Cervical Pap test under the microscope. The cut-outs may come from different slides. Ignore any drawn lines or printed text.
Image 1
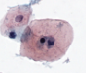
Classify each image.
Superficial squamous cell(s). Category: normal cellular component.
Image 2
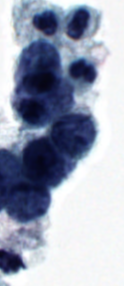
Endometrial cells.
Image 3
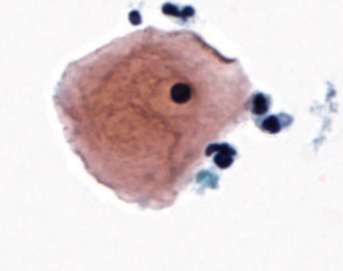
The finding here is superficial squamous cell(s).
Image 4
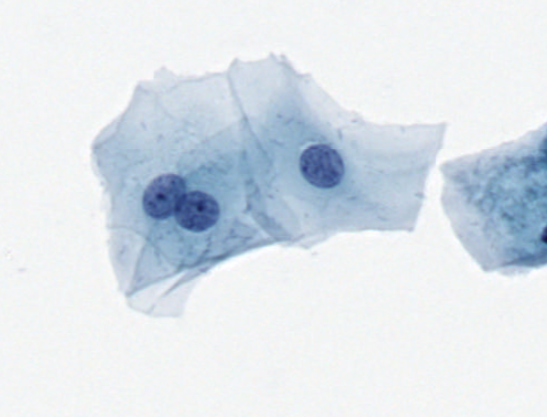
This shows intermediate squamous cell(s).
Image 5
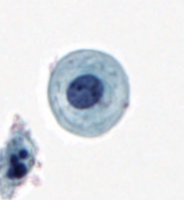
This shows parabasal cell(s).